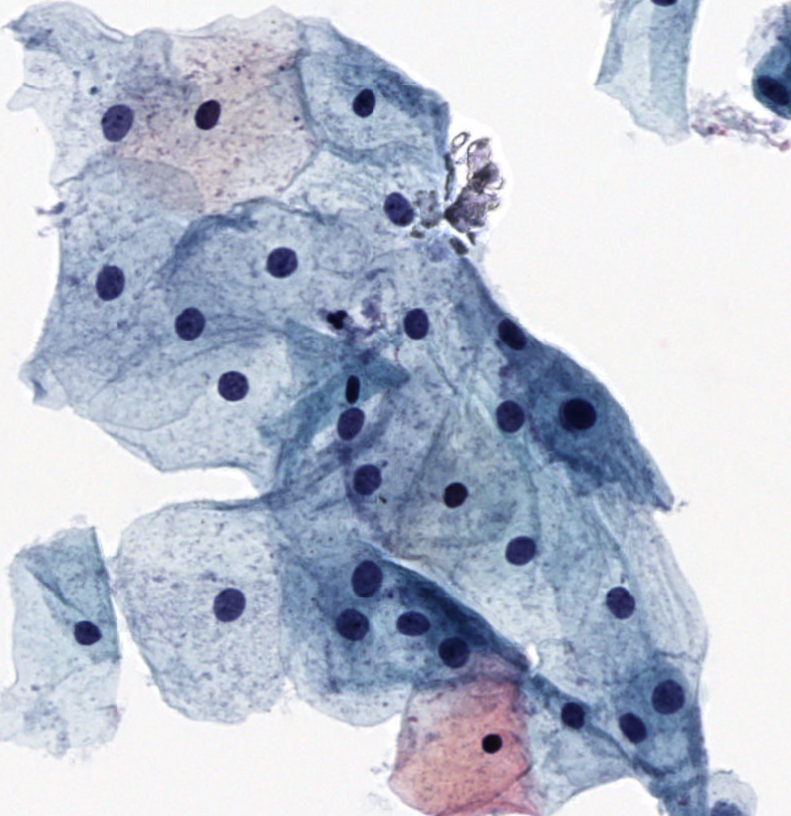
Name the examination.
Cervical cytology, Papanicolaou stain.
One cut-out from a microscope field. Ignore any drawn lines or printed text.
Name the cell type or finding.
Interpretation: superficial squamous cell(s).